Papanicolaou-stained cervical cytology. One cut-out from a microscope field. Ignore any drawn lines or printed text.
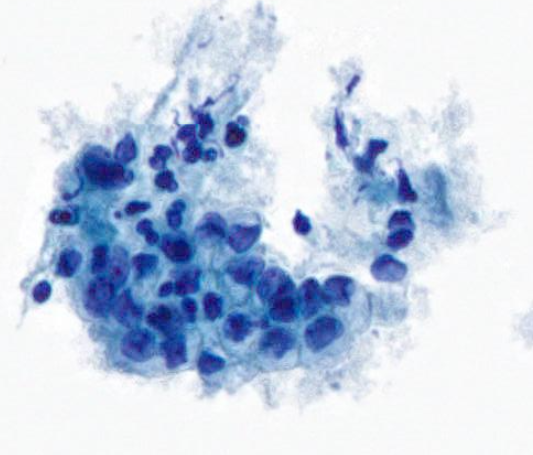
Finding: endocervical glandular cell(s)
Category: normal cellular component